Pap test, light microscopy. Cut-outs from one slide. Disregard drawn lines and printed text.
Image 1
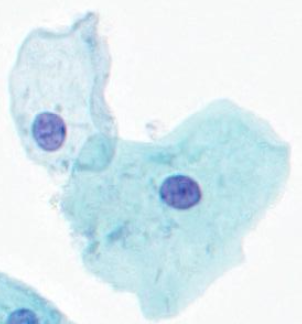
Intermediate squamous cell(s). Category: normal cellular component.
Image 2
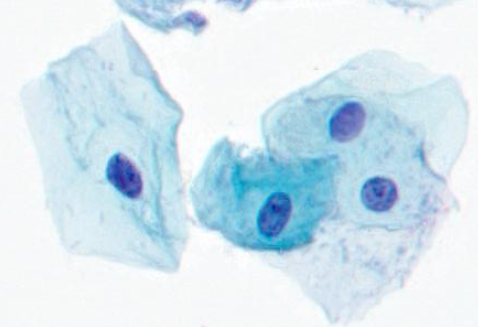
Read as intermediate squamous cell(s).
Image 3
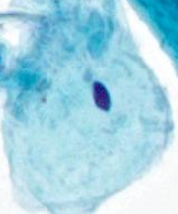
The finding here is superficial squamous cell(s).
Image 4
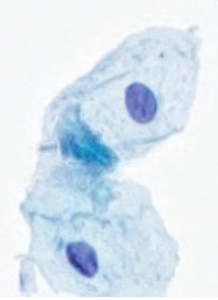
The finding here is intermediate squamous cell(s).
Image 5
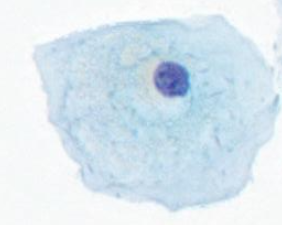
Interpretation: intermediate squamous cell(s).
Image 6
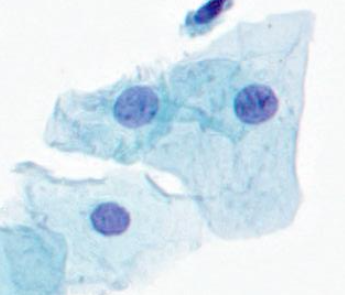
The finding here is intermediate squamous cell(s).